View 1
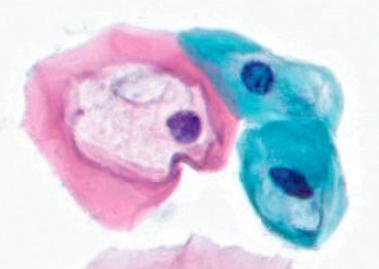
Gynecologic cytology (Pap test).
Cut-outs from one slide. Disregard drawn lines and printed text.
{"finding": "LSIL", "category": "epithelial cell abnormality, squamous"}
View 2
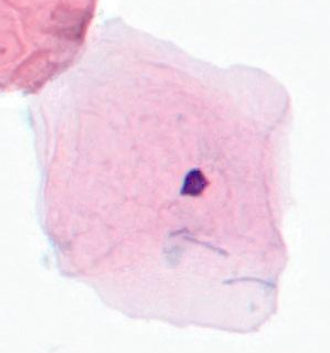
{"finding": "superficial squamous cell(s)", "category": "normal cellular component"}
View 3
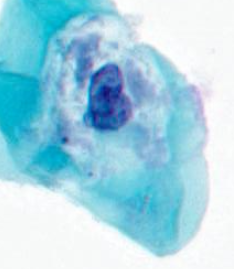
{"finding": "LSIL", "category": "epithelial cell abnormality, squamous"}
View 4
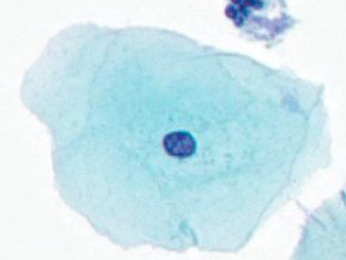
{"finding": "superficial squamous cell(s)", "category": "normal cellular component"}
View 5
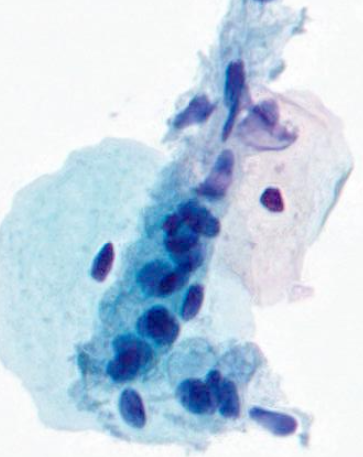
{"finding": "endocervical cell(s)", "category": "normal cellular component"}